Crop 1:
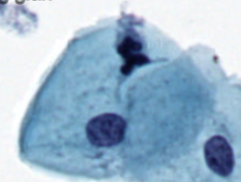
Cervical cytology, Papanicolaou stain.
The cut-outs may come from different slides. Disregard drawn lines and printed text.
Finding: intermediate squamous cell(s)
Category: normal cellular component
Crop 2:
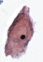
Finding: superficial squamous cell(s)
Category: normal cellular component
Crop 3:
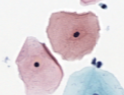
Finding: superficial squamous cell(s)
Category: normal cellular component
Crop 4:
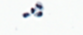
Finding: neutrophil(s)
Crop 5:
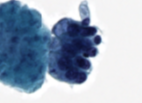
Finding: endocervical cell(s)
Category: normal cellular component